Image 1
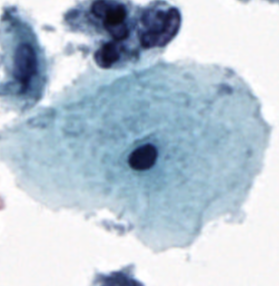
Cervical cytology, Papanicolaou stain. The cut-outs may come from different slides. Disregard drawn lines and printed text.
{"finding": "superficial squamous cell(s)", "category": "normal cellular component"}
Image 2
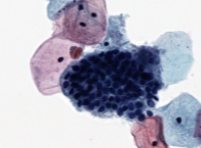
{"finding": "endocervical cell(s)", "category": "normal cellular component"}
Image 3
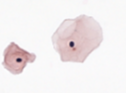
{"finding": "superficial squamous cell(s)", "category": "normal cellular component"}
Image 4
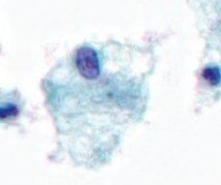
{"finding": "histiocyte(s)"}
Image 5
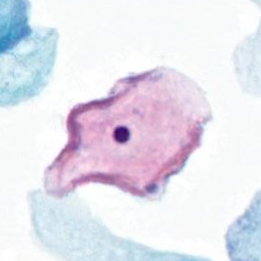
{"finding": "superficial squamous cell(s)", "category": "normal cellular component"}
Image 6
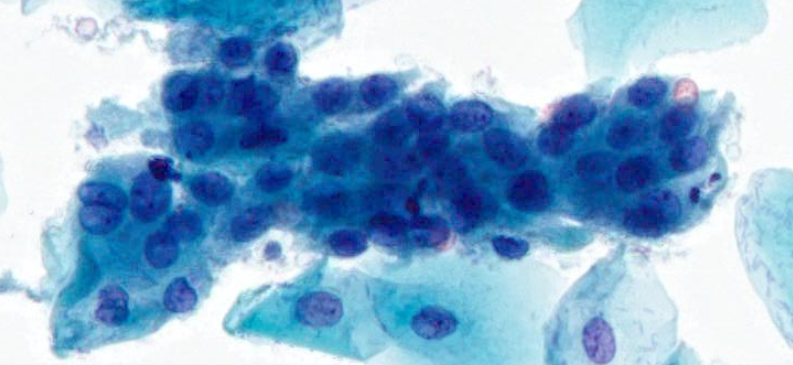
{"finding": "squamous metaplasia", "category": "non-neoplastic finding"}